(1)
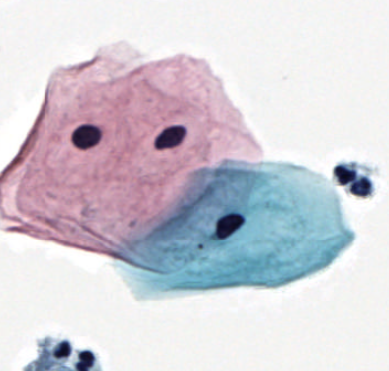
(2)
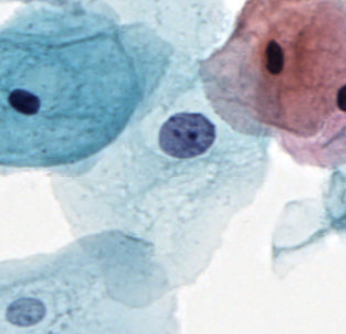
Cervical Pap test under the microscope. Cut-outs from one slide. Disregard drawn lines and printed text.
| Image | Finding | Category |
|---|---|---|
| 1 | superficial squamous cell(s) | normal cellular component |
| 2 | intermediate squamous cell(s) | normal cellular component |